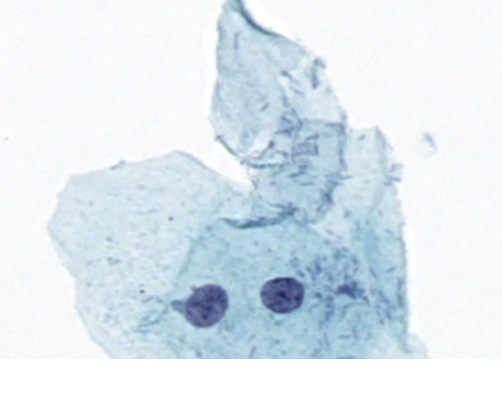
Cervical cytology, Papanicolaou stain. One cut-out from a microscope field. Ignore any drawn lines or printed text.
Seen here: intermediate squamous cell(s) (category: normal cellular component).